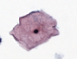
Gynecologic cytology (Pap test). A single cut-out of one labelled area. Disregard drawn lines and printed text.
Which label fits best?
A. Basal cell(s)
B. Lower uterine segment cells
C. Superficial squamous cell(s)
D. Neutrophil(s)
C. Superficial squamous cell(s)